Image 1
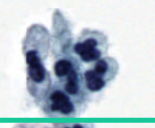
Cervical Pap test under the microscope.
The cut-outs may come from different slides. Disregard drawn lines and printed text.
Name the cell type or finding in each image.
Interpretation: polymorphonuclear neutrophil(s).
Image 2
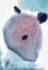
Interpretation: superficial squamous cell(s).
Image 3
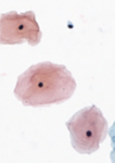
Interpretation: superficial squamous cell(s).
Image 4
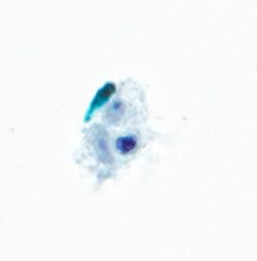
The finding here is Trichomonas vaginalis.